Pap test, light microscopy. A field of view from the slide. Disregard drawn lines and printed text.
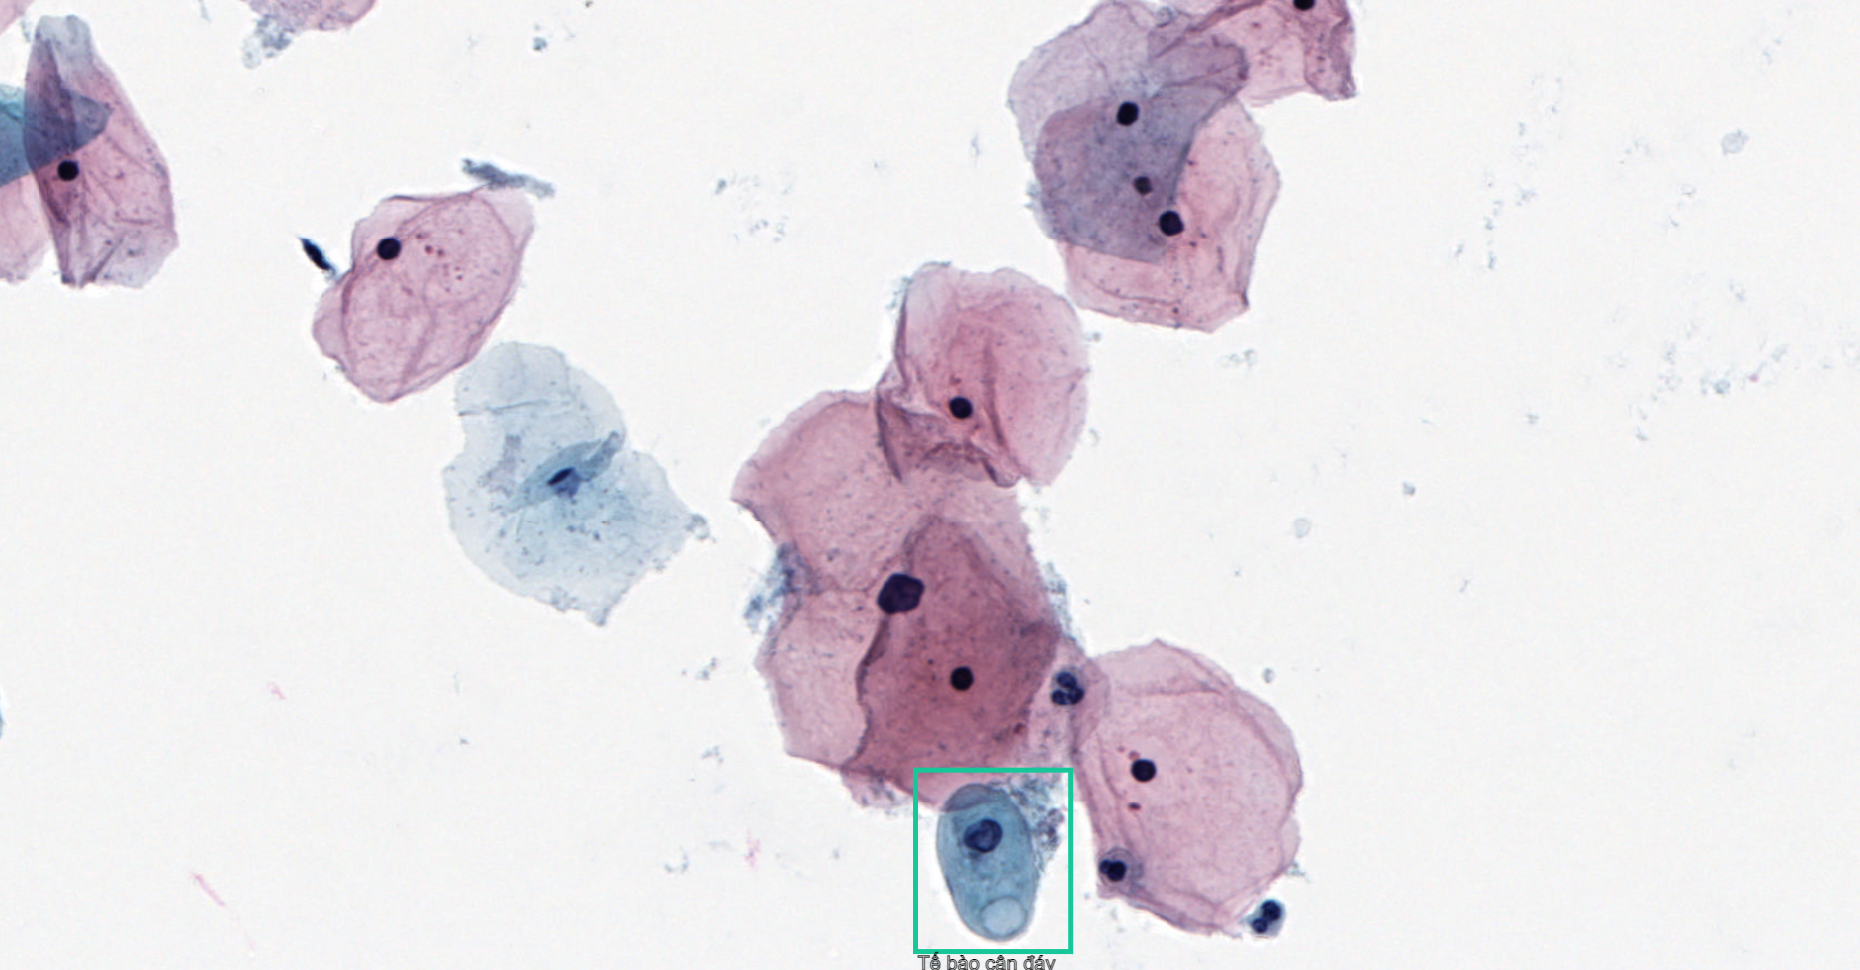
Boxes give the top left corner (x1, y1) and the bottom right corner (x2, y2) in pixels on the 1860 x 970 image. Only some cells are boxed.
Superficial squamous cell(s) at x1=251, y1=104, x2=704, y2=652
Superficial squamous cell(s) at x1=677, y1=215, x2=1309, y2=810
Superficial squamous cell(s) at x1=1012, y1=0, x2=1405, y2=351